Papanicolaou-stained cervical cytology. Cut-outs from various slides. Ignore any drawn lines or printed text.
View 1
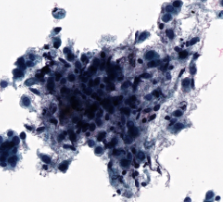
The finding here is atypical squamous cells, cannot exclude HSIL (ASC-H).
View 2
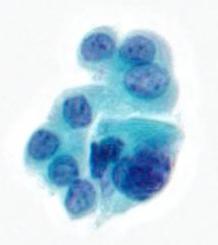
The finding here is HSIL.
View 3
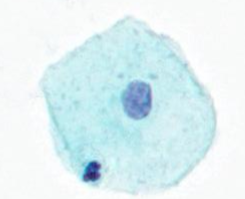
Read as intermediate squamous cell(s).
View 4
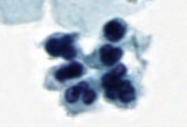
Interpretation: neutrophil(s).
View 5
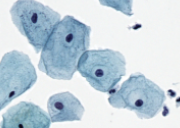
Interpretation: intermediate squamous cell(s).
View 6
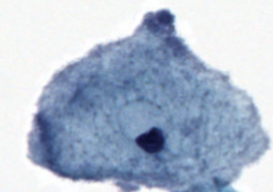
This shows superficial squamous cell(s).
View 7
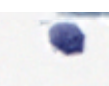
Interpretation: lymphocyte(s).
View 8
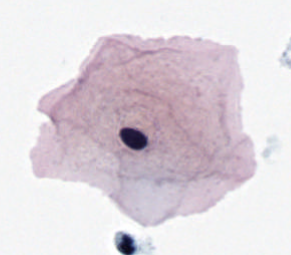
This shows superficial squamous cell(s).